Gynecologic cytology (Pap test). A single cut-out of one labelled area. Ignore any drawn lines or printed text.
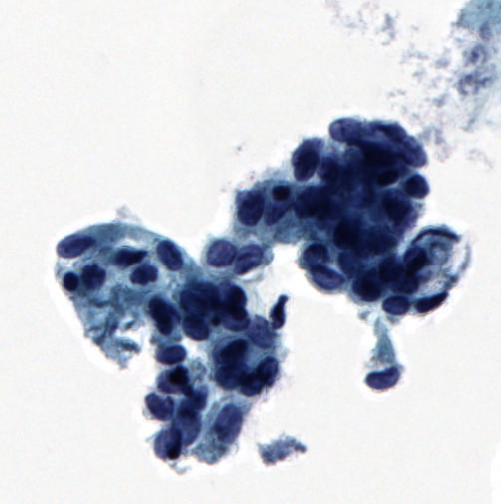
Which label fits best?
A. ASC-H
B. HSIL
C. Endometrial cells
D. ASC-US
B. HSIL